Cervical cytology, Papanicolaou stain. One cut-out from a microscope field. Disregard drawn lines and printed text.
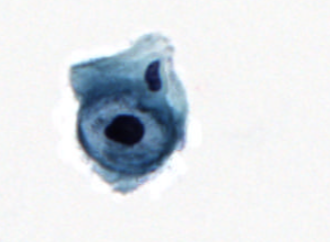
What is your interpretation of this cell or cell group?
This shows low-grade squamous intraepithelial lesion (LSIL).